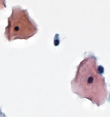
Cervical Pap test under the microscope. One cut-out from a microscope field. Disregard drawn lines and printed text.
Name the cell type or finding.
Interpretation: superficial squamous cell(s).